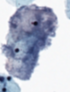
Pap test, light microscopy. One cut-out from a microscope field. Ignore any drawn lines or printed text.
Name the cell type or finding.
The finding here is shift in flora suggestive of bacterial vaginosis.